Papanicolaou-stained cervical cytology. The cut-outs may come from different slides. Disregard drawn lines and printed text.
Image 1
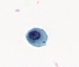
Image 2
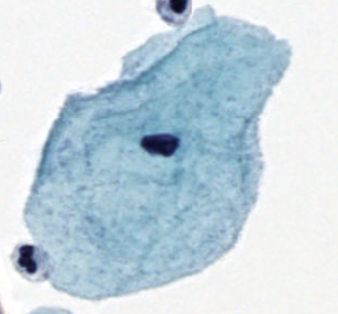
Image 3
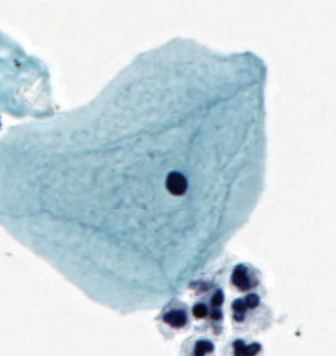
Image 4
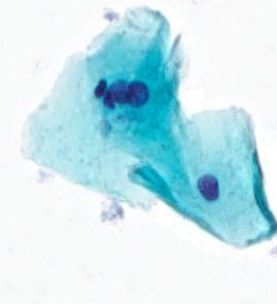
Image 1: parabasal cell(s)
Image 2: superficial squamous cell(s)
Image 3: superficial squamous cell(s)
Image 4: intermediate squamous cell(s)